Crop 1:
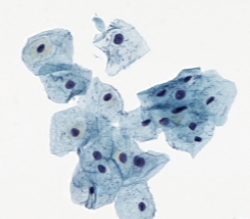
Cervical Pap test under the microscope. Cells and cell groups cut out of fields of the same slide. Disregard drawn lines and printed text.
Interpretation: intermediate squamous cell(s).
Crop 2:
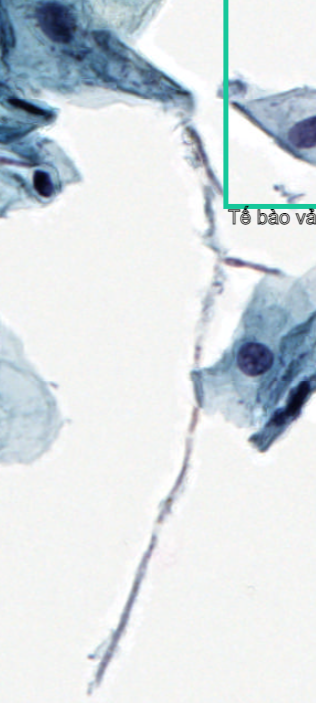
Fungal organisms morphologically consistent with Candida spp. Category: organism.
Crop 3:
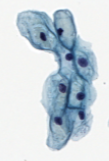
Read as intermediate squamous cell(s).
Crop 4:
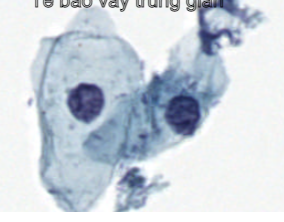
Interpretation: intermediate squamous cell(s).
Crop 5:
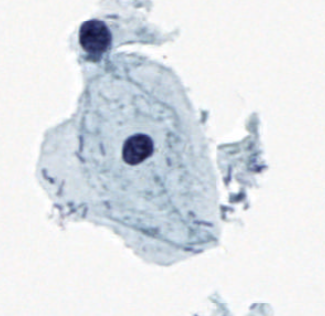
The finding here is intermediate squamous cell(s).